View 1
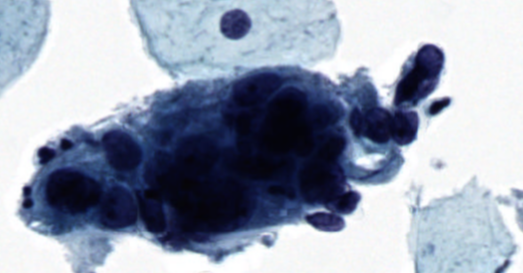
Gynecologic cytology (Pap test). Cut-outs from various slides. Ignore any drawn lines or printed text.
Atypical squamous cells, cannot exclude HSIL (ASC-H).
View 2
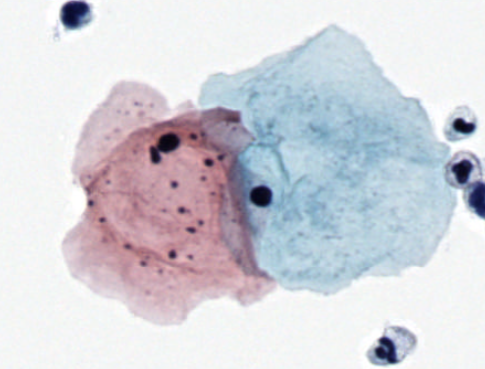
Interpretation: superficial squamous cell(s).
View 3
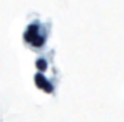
The finding here is polymorphonuclear neutrophil(s).
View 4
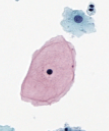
Read as superficial squamous cell(s).
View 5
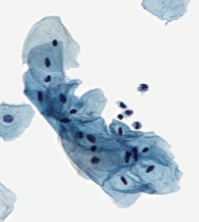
Seen here: intermediate squamous cell(s) (category: normal cellular component).
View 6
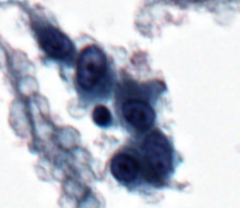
Atypical glandular cells, not otherwise specified (AGC-NOS).